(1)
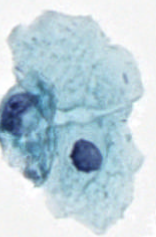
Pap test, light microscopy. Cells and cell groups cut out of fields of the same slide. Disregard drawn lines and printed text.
{"finding": "intermediate squamous cell(s)", "category": "normal cellular component"}
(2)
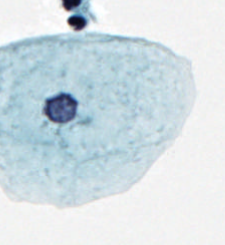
{"finding": "intermediate squamous cell(s)", "category": "normal cellular component"}
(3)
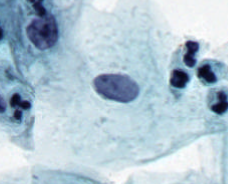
{"finding": "intermediate squamous cell(s)", "category": "normal cellular component"}